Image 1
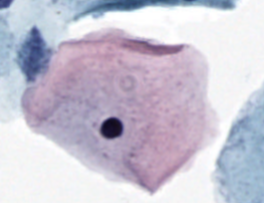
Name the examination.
Gynecologic cytology (Pap test).
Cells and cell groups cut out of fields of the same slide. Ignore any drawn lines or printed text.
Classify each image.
Seen here: superficial squamous cell(s) (category: normal cellular component).
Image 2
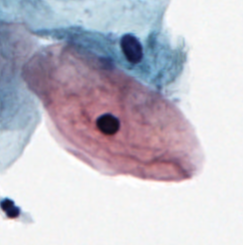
Superficial squamous cell(s). Category: normal cellular component.
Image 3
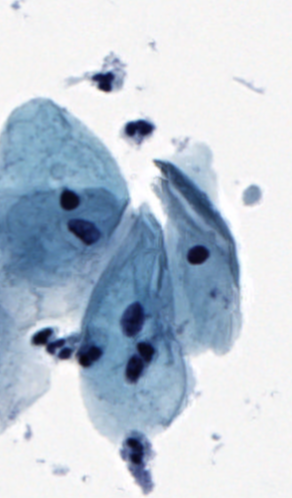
Read as superficial squamous cell(s).
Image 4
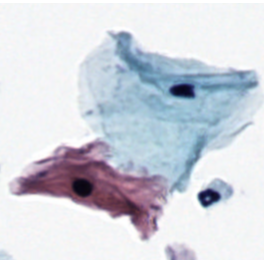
Read as superficial squamous cell(s).
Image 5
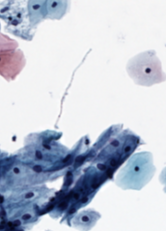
The finding here is fungal organisms morphologically consistent with Candida spp.
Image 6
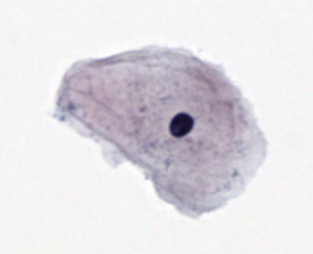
The finding here is superficial squamous cell(s).
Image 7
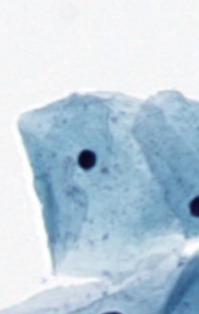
Superficial squamous cell(s).
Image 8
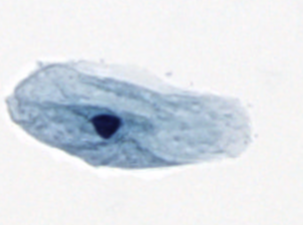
Read as superficial squamous cell(s).